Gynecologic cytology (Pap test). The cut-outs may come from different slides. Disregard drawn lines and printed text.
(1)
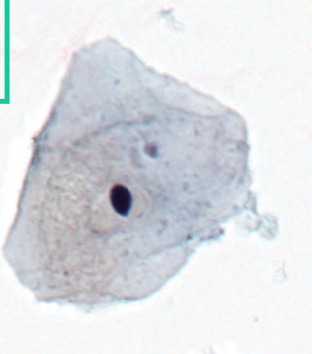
Finding: superficial squamous cell(s)
Category: normal cellular component
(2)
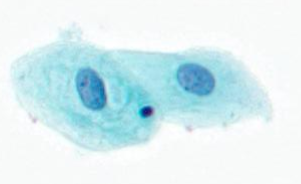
Finding: squamous metaplasia
Category: non-neoplastic finding
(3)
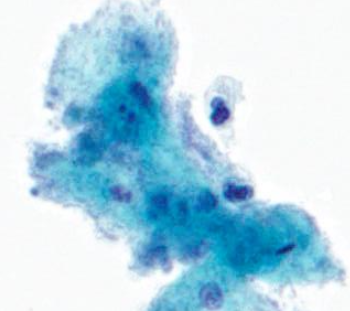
Finding: Trichomonas vaginalis
Category: organism
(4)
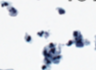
Finding: polymorphonuclear neutrophil(s)
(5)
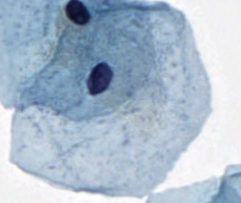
Finding: intermediate squamous cell(s)
Category: normal cellular component
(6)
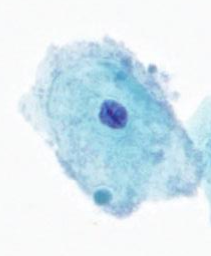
Finding: intermediate squamous cell(s)
Category: normal cellular component
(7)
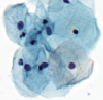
Finding: intermediate squamous cell(s)
Category: normal cellular component
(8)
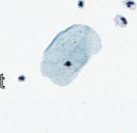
Finding: superficial squamous cell(s)
Category: normal cellular component